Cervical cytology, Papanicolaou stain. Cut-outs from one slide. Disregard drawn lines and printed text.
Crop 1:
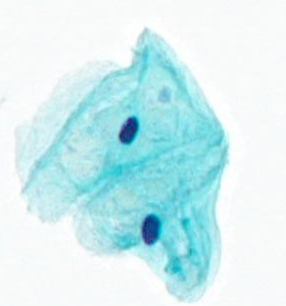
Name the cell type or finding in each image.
Superficial squamous cell(s).
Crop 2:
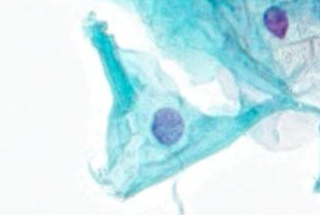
Seen here: intermediate squamous cell(s) (category: normal cellular component).
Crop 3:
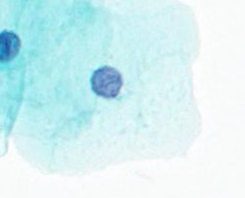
This shows intermediate squamous cell(s).
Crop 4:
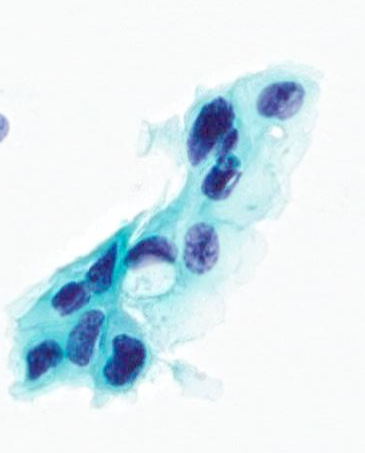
This shows atypical squamous cells, cannot exclude HSIL (ASC-H).
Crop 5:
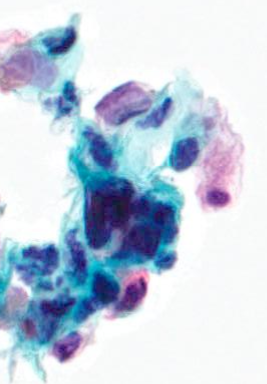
Interpretation: HSIL.
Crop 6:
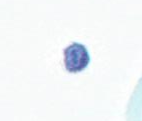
Interpretation: lymphocyte(s).